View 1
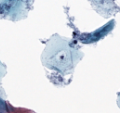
Papanicolaou-stained cervical cytology.
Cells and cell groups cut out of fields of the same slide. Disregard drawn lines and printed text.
{"finding": "ASC-US", "category": "epithelial cell abnormality, squamous"}
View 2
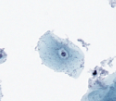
{"finding": "squamous cell(s) with a perinuclear halo"}
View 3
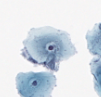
{"finding": "squamous cell(s) with a perinuclear halo"}
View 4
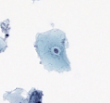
{"finding": "squamous cell(s) with a perinuclear halo"}